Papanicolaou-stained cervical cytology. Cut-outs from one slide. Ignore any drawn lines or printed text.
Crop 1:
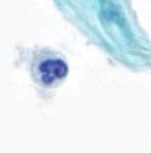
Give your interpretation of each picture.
Read as polymorphonuclear neutrophil(s).
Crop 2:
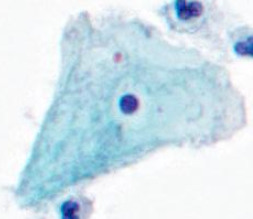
The finding here is superficial squamous cell(s).